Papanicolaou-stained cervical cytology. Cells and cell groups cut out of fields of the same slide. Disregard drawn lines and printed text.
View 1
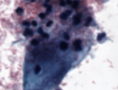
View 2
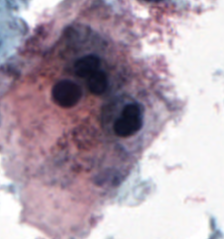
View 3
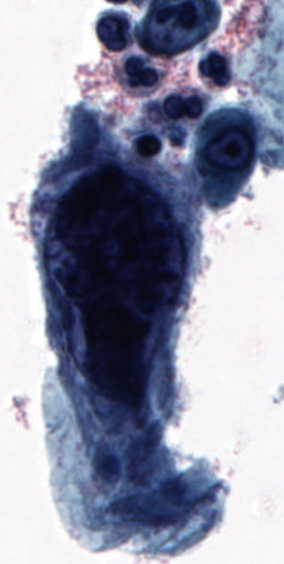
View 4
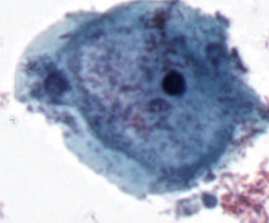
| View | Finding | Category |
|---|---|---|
| 1 | shift in flora suggestive of bacterial vaginosis | organism |
| 2 | superficial squamous cell(s) | normal cellular component |
| 3 | cellular changes consistent with herpes simplex virus | organism |
| 4 | shift in flora suggestive of bacterial vaginosis | organism |